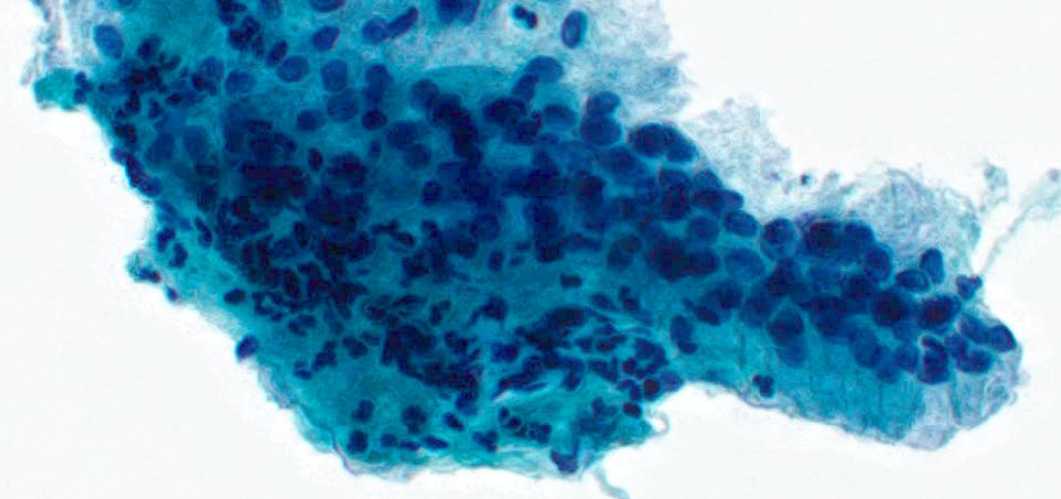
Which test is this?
Cervical cytology, Papanicolaou stain.
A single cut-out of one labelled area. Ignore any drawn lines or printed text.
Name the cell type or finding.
Endocervical cell(s). Category: normal cellular component.